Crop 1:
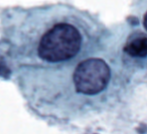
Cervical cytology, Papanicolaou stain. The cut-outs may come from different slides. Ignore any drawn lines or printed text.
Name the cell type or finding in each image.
The finding here is atypical squamous cells, cannot exclude HSIL (ASC-H).
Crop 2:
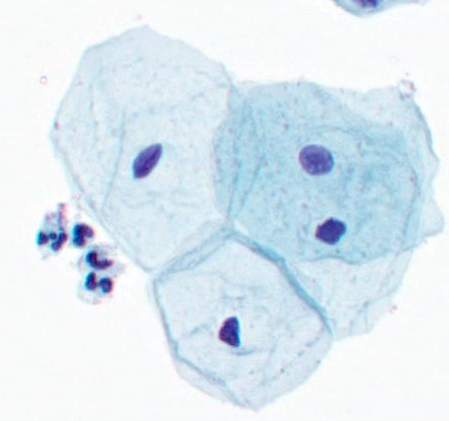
Intermediate squamous cell(s).